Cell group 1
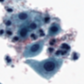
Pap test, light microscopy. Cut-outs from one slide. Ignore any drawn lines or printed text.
Finding: squamous metaplasia
Category: non-neoplastic finding
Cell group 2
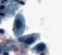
Finding: parabasal cell(s)
Category: normal cellular component
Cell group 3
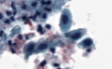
Finding: squamous metaplasia
Category: non-neoplastic finding
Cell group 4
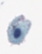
Finding: parabasal cell(s)
Category: normal cellular component
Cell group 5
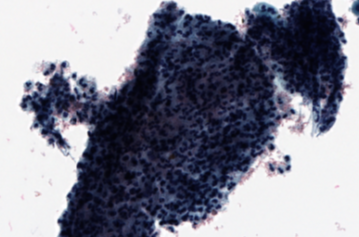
Finding: polymorphonuclear neutrophil(s)